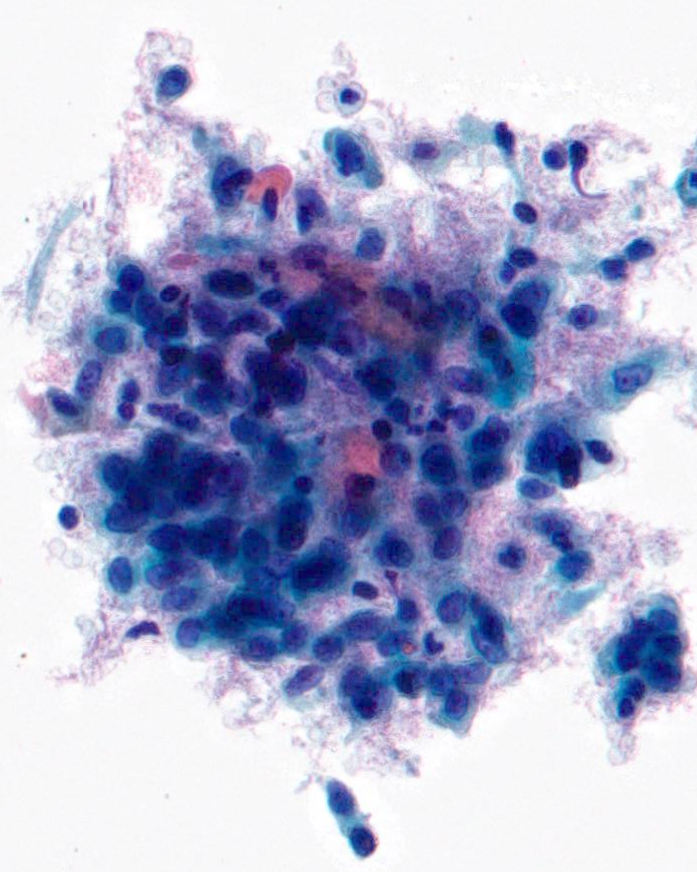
Cervical cytology, Papanicolaou stain.
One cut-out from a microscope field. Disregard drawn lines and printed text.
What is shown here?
Interpretation: squamous cell carcinoma.